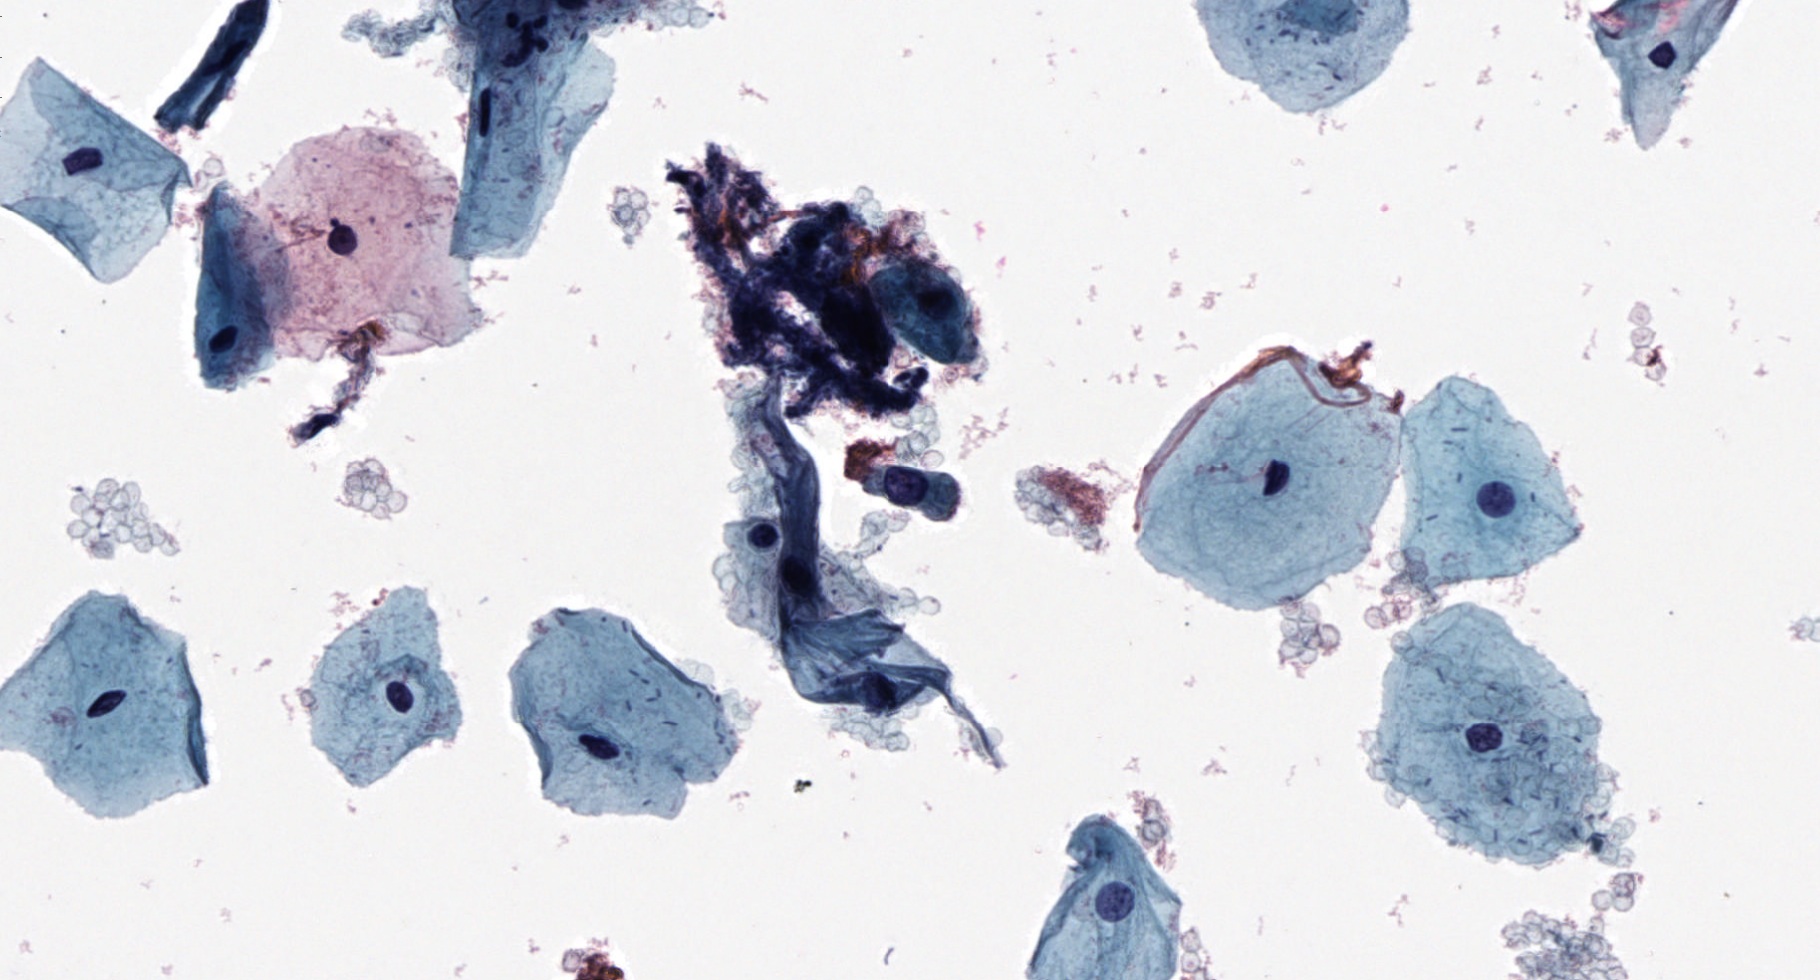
Cervical Pap test under the microscope.
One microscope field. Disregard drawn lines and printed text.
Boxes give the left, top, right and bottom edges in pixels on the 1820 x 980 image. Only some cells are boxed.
1. Intermediate squamous cell(s): left=0, top=563, right=222, bottom=853
2. Superficial squamous cell(s): left=230, top=108, right=583, bottom=434
3. Intermediate squamous cell(s): left=464, top=529, right=772, bottom=853
4. Endocervical glandular cell(s): left=843, top=437, right=983, bottom=544
5. Intermediate squamous cell(s): left=1115, top=311, right=1419, bottom=639
6. Intermediate squamous cell(s): left=1364, top=323, right=1612, bottom=661
7. Intermediate squamous cell(s): left=1364, top=581, right=1638, bottom=925